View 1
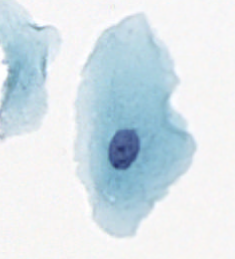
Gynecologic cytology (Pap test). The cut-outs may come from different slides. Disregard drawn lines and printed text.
Read as intermediate squamous cell(s).
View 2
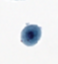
Seen here: squamous metaplasia (category: non-neoplastic finding).
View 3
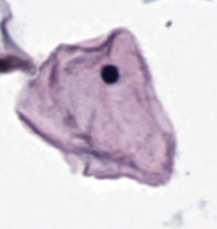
Superficial squamous cell(s). Category: normal cellular component.
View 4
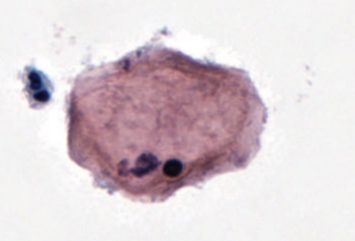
This shows superficial squamous cell(s).
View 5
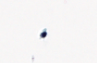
Read as polymorphonuclear neutrophil(s).